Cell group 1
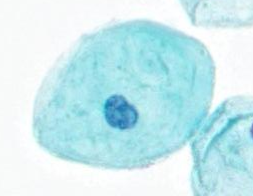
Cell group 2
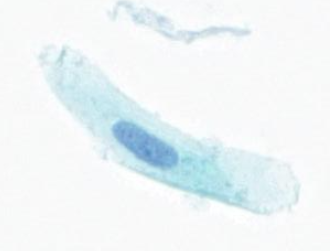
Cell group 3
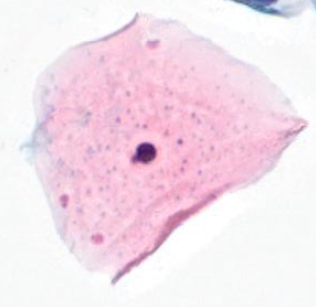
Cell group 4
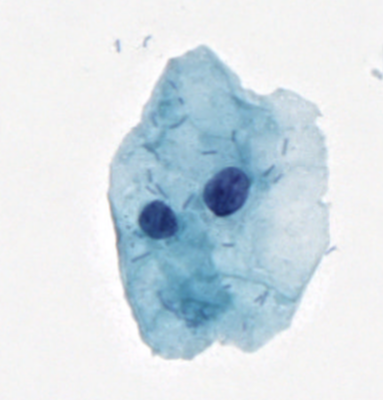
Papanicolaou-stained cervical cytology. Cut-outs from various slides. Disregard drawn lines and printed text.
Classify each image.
Cell group 1: intermediate squamous cell(s)
Cell group 2: squamous metaplasia
Cell group 3: superficial squamous cell(s)
Cell group 4: intermediate squamous cell(s)